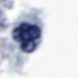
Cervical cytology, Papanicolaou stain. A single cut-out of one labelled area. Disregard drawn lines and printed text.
The finding here is neutrophil(s).